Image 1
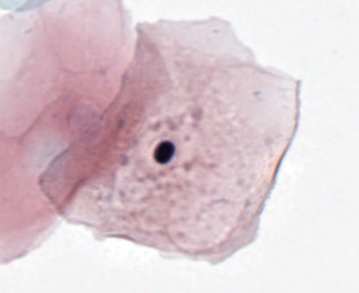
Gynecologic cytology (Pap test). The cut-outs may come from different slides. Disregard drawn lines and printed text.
Finding: superficial squamous cell(s)
Category: normal cellular component
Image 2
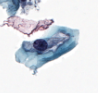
Finding: LSIL
Category: epithelial cell abnormality, squamous